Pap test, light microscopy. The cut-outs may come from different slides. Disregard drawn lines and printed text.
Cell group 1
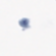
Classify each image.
This shows Trichomonas vaginalis.
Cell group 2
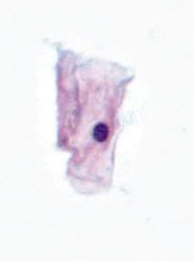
Superficial squamous cell(s).